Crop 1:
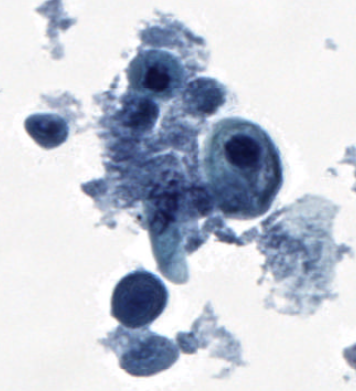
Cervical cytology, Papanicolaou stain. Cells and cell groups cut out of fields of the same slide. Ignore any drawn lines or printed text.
Parabasal cell(s).
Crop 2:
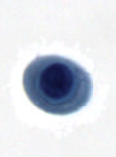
Read as parabasal cell(s).
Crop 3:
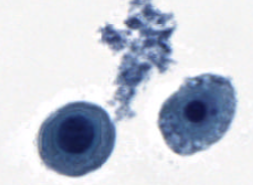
Parabasal cell(s). Category: normal cellular component.